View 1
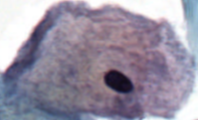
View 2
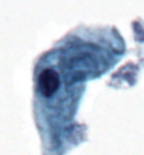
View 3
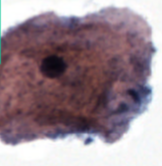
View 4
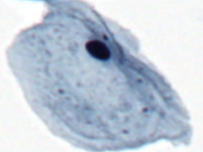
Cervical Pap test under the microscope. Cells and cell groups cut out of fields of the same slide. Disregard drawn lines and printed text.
View 1: superficial squamous cell(s)
View 2: intermediate squamous cell(s)
View 3: Gardnerella vaginalis (shift in flora suggestive of bacterial vaginosis)
View 4: superficial squamous cell(s)